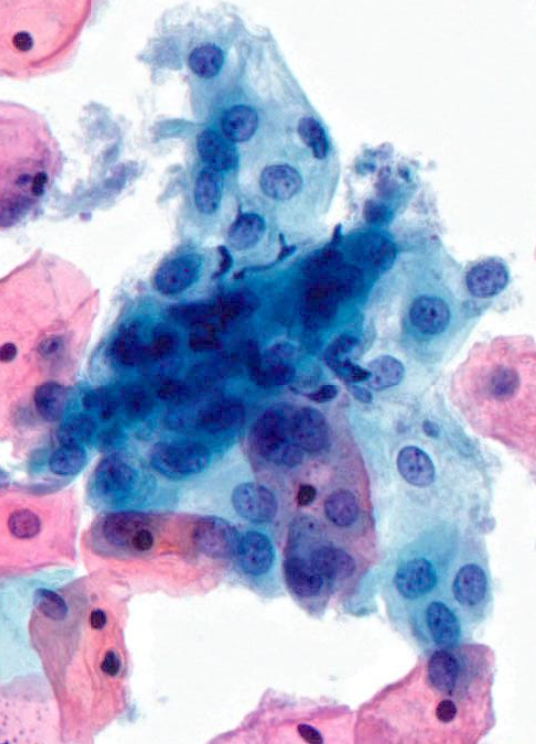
Cervical cytology, Papanicolaou stain.
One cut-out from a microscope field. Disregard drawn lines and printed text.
{"finding": "intermediate squamous cell(s)", "category": "normal cellular component"}